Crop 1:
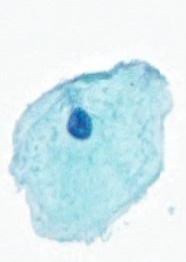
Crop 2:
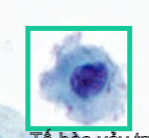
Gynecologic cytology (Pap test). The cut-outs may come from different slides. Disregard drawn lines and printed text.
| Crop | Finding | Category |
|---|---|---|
| 1 | intermediate squamous cell(s) | normal cellular component |
| 2 | ASC-US | epithelial cell abnormality, squamous |